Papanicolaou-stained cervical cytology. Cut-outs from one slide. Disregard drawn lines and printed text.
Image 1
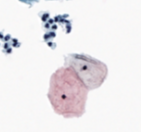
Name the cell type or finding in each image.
Interpretation: superficial squamous cell(s).
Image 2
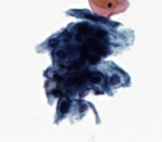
This shows LSIL.
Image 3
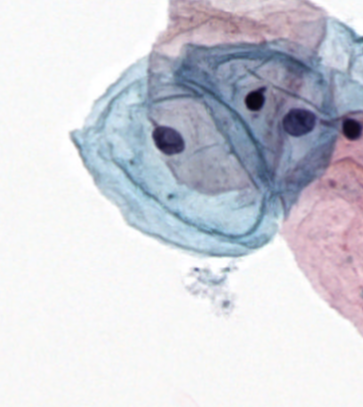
This shows intermediate squamous cell(s).